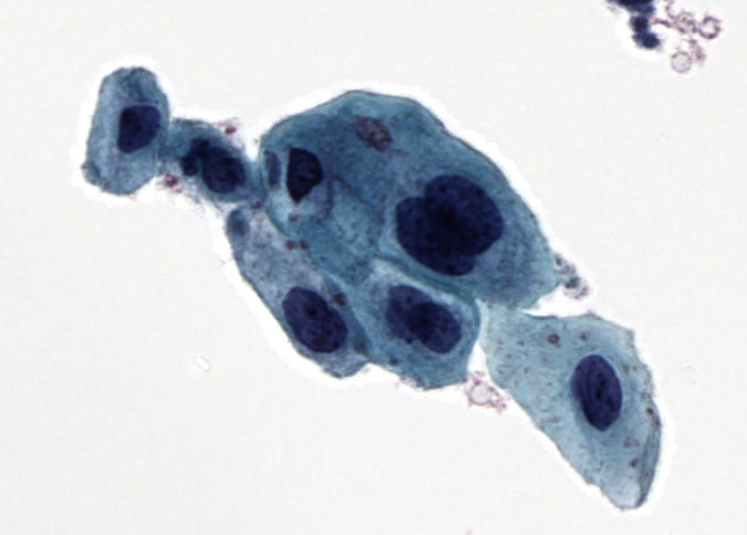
Papanicolaou-stained cervical cytology.
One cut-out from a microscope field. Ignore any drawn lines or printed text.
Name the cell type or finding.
The finding here is ASC-H.